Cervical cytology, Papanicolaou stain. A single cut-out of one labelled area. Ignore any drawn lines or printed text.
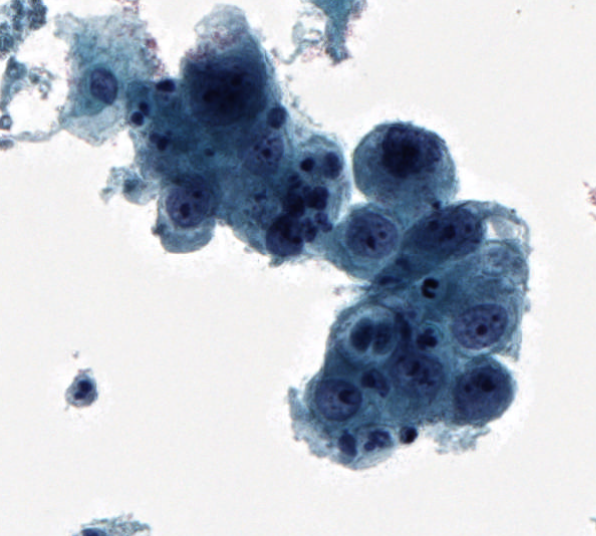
Finding: high-grade squamous intraepithelial lesion (HSIL)
Category: epithelial cell abnormality, squamous